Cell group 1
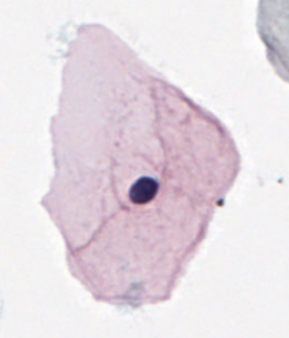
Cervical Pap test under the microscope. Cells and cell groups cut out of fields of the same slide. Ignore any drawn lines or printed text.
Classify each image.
Seen here: superficial squamous cell(s) (category: normal cellular component).
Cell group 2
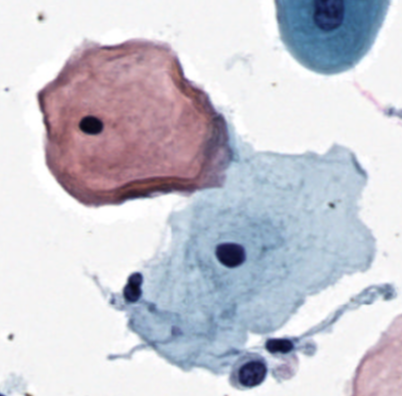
Superficial squamous cell(s). Category: normal cellular component.
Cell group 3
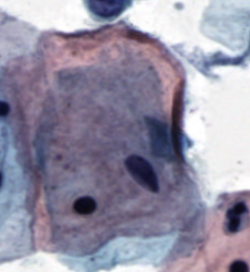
This shows superficial squamous cell(s).
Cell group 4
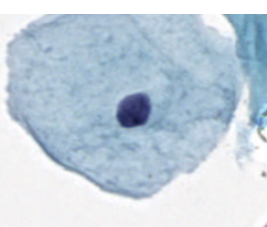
This shows intermediate squamous cell(s).
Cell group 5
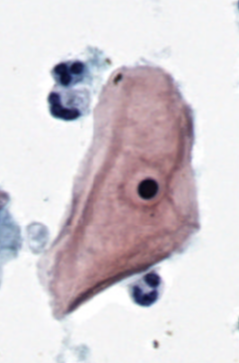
This shows superficial squamous cell(s).